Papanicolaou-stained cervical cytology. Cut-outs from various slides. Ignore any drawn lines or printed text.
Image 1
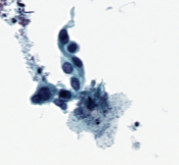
Seen here: HSIL (category: epithelial cell abnormality, squamous).
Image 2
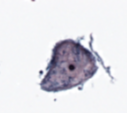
This shows Gardnerella vaginalis.
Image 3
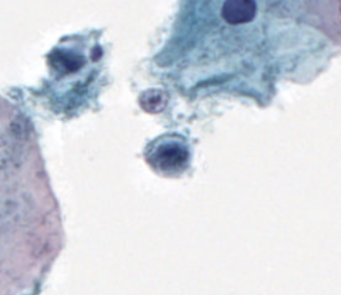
Seen here: Trichomonas vaginalis (category: organism).
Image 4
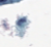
Trichomonas vaginalis. Category: organism.
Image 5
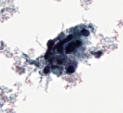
HSIL. Category: epithelial cell abnormality, squamous.